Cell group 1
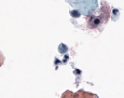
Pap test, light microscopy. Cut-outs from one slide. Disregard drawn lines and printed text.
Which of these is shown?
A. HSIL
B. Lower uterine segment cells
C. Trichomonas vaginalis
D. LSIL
C. Trichomonas vaginalis
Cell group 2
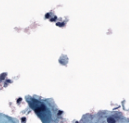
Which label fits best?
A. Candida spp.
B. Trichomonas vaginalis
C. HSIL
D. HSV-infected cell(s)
B. Trichomonas vaginalis